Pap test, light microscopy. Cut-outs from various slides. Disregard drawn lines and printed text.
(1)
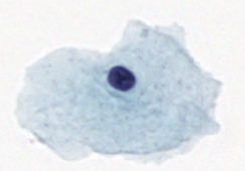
Read as intermediate squamous cell(s).
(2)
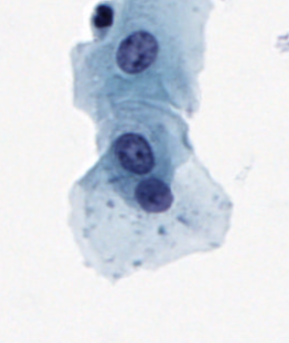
Seen here: intermediate squamous cell(s) (category: normal cellular component).
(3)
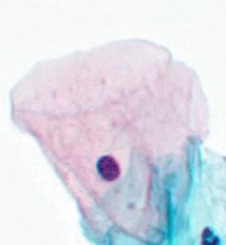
Superficial squamous cell(s).
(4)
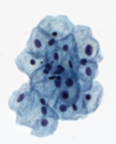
Read as ASC-US.
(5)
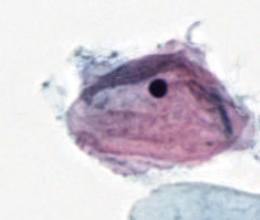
Superficial squamous cell(s).